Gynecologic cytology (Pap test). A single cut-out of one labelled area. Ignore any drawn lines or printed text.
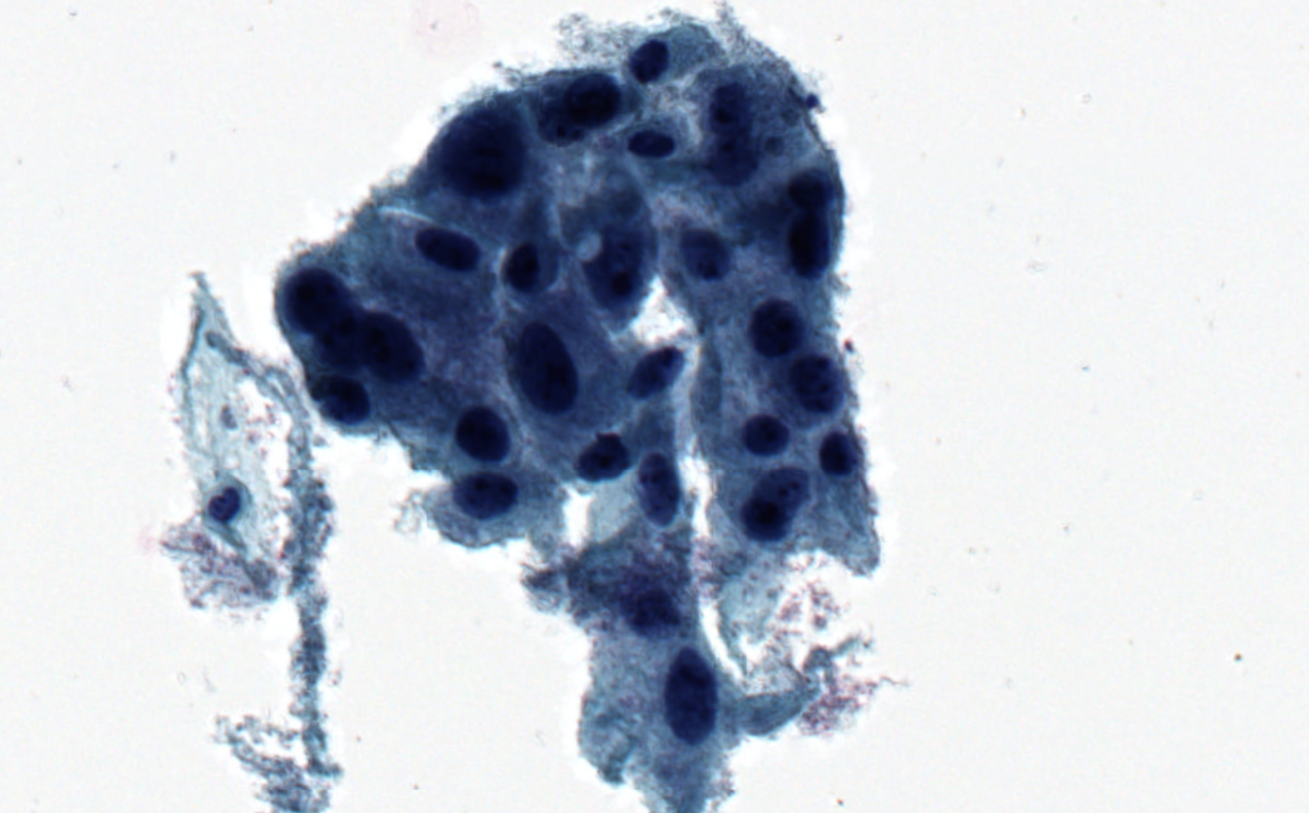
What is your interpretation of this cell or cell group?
Read as endocervical glandular cell(s).